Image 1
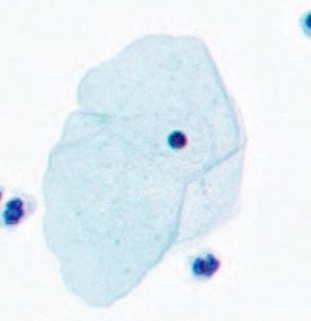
Papanicolaou-stained cervical cytology.
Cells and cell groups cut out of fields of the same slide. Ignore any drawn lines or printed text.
Finding: superficial squamous cell(s)
Category: normal cellular component
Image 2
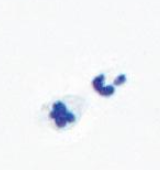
Finding: neutrophil(s)
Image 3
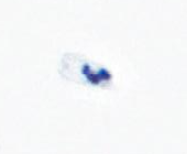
Finding: neutrophil(s)
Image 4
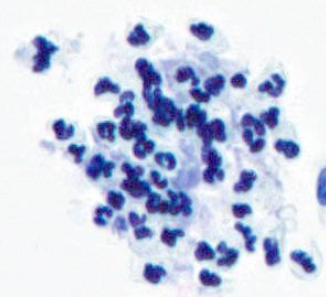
Finding: neutrophil(s)
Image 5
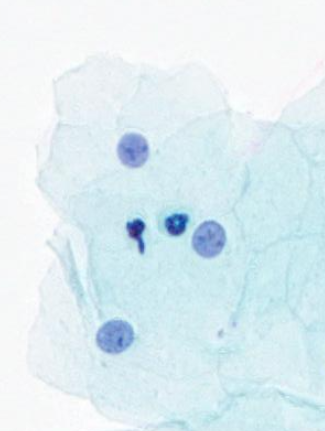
Finding: intermediate squamous cell(s)
Category: normal cellular component
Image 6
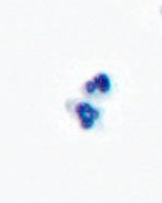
Finding: neutrophil(s)